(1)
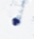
Cervical Pap test under the microscope.
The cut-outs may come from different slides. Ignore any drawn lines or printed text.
Read as neutrophil(s).
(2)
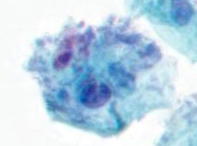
Gardnerella vaginalis.
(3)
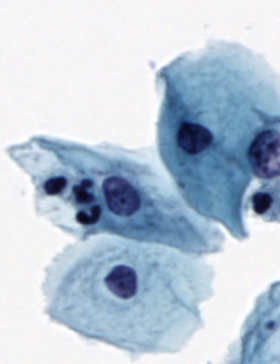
Intermediate squamous cell(s). Category: normal cellular component.
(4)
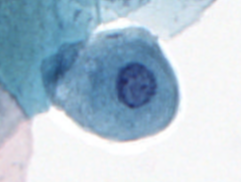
Read as parabasal cell(s).
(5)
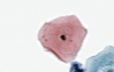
Superficial squamous cell(s). Category: normal cellular component.